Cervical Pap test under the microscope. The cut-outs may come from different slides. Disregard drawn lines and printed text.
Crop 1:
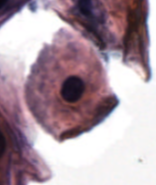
Interpretation: superficial squamous cell(s).
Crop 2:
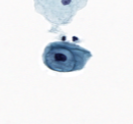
Low-grade squamous intraepithelial lesion (LSIL). Category: epithelial cell abnormality, squamous.
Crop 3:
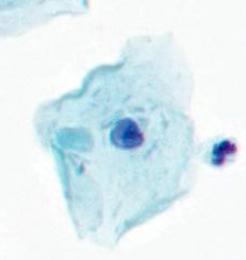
Read as superficial squamous cell(s).
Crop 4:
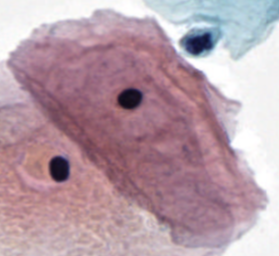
Seen here: superficial squamous cell(s) (category: normal cellular component).
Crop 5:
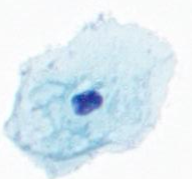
Intermediate squamous cell(s).
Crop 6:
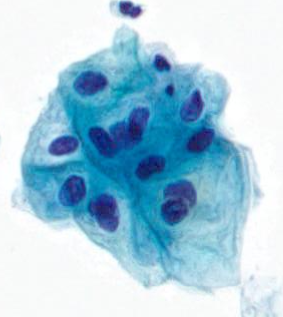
Read as ASC-US.